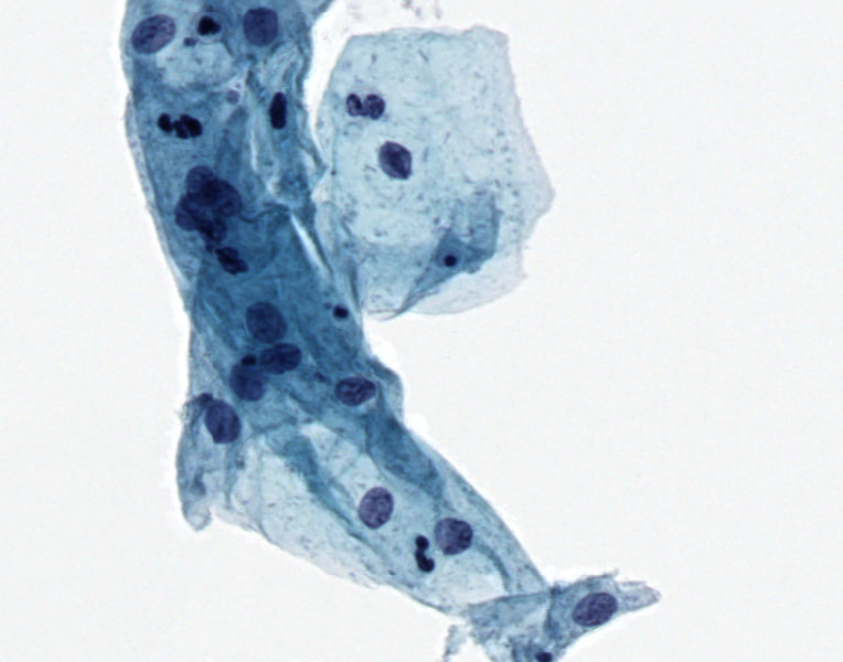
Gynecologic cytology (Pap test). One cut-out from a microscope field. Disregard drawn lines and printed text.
The finding here is intermediate squamous cell(s).